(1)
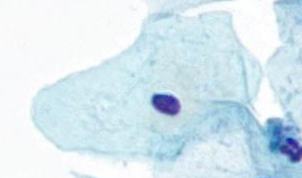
Papanicolaou-stained cervical cytology.
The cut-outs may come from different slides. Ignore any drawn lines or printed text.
Interpretation: superficial squamous cell(s).
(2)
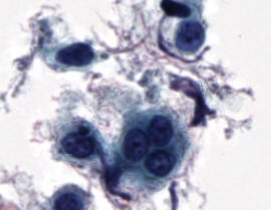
The finding here is HSIL.
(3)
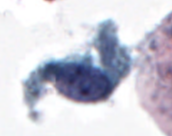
Interpretation: endocervical cell(s).
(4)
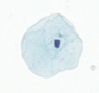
Seen here: superficial squamous cell(s) (category: normal cellular component).
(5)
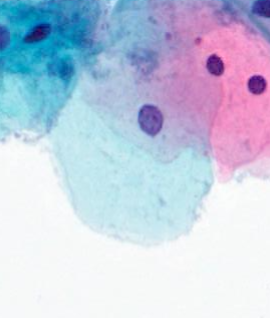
Interpretation: superficial squamous cell(s).
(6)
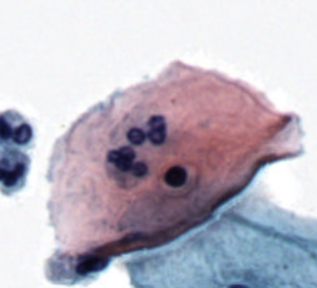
The finding here is superficial squamous cell(s).